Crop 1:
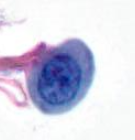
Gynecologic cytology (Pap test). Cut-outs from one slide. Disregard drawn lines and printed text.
Read as squamous metaplasia.
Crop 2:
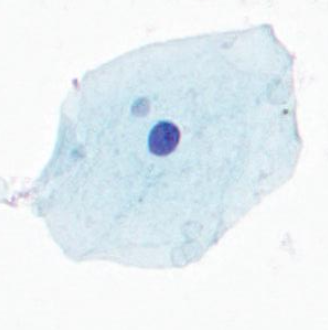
Intermediate squamous cell(s). Category: normal cellular component.
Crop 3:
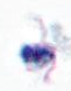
This shows neutrophil(s).
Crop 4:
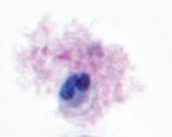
Neutrophil(s).
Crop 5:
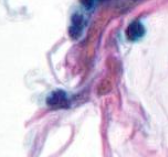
Read as neutrophil(s).
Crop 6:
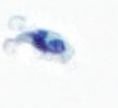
Interpretation: neutrophil(s).
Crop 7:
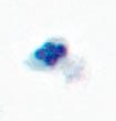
Neutrophil(s).
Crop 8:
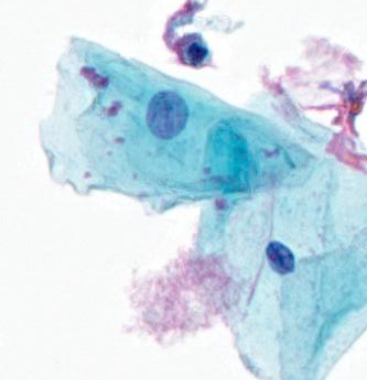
Intermediate squamous cell(s). Category: normal cellular component.